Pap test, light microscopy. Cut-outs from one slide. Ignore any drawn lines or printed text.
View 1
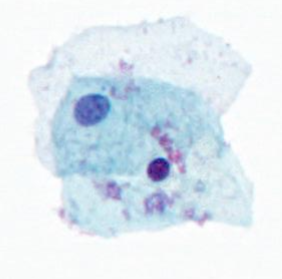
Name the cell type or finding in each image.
This shows intermediate squamous cell(s).
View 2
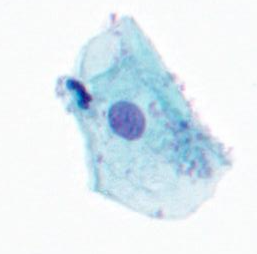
Read as intermediate squamous cell(s).
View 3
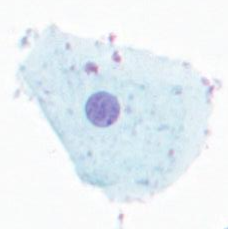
The finding here is intermediate squamous cell(s).
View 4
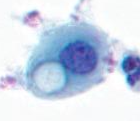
Seen here: parabasal cell(s) (category: normal cellular component).